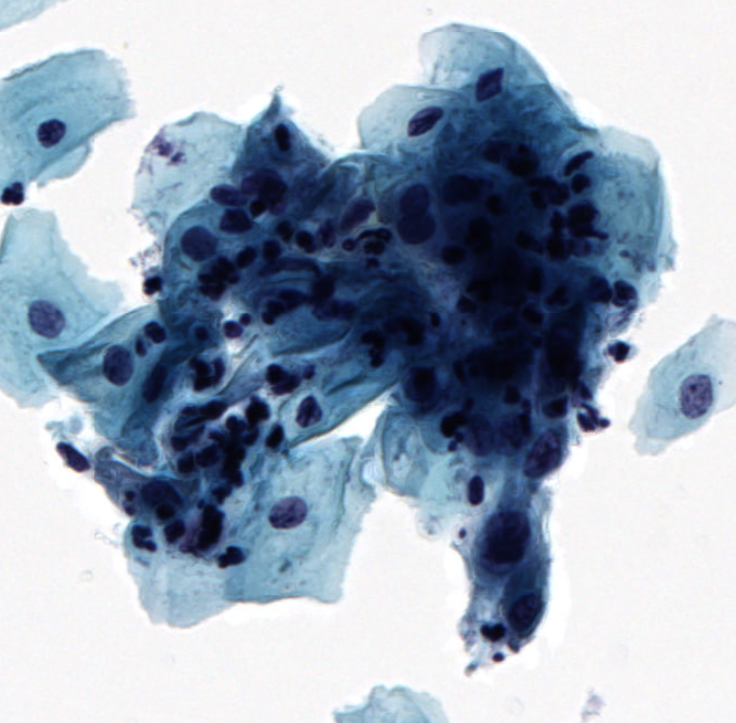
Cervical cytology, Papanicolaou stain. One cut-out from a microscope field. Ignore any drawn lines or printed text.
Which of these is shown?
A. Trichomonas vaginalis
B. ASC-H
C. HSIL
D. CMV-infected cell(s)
B. ASC-H